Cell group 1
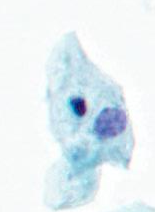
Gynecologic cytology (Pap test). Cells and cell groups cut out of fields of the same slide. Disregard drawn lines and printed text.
Intermediate squamous cell(s).
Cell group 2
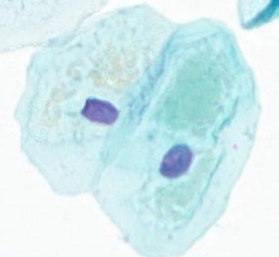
Read as intermediate squamous cell(s).
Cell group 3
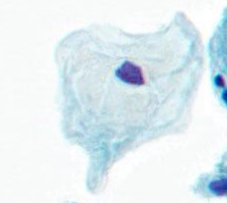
Read as intermediate squamous cell(s).
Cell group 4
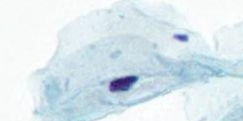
Superficial squamous cell(s).